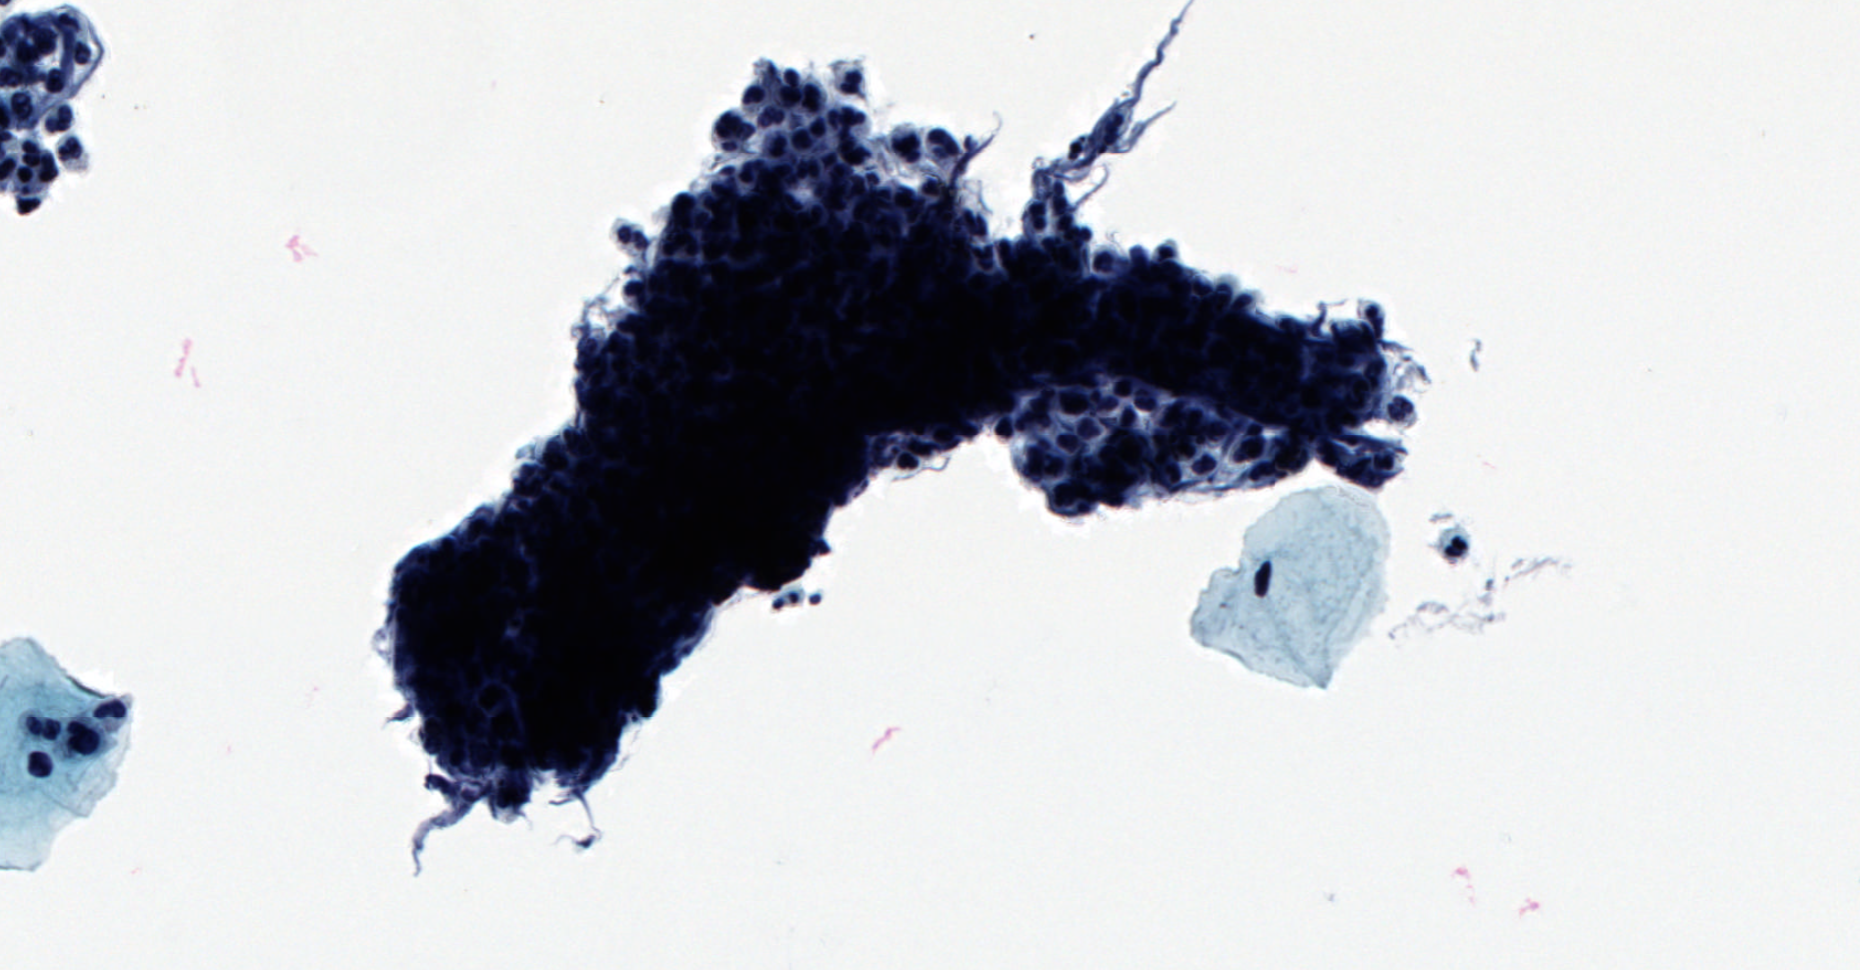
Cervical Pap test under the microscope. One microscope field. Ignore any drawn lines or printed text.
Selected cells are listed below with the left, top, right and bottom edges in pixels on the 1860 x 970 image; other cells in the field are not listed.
- left=0, top=587, right=223, bottom=904: intermediate squamous cell(s)
- left=1160, top=464, right=1405, bottom=733: intermediate squamous cell(s)